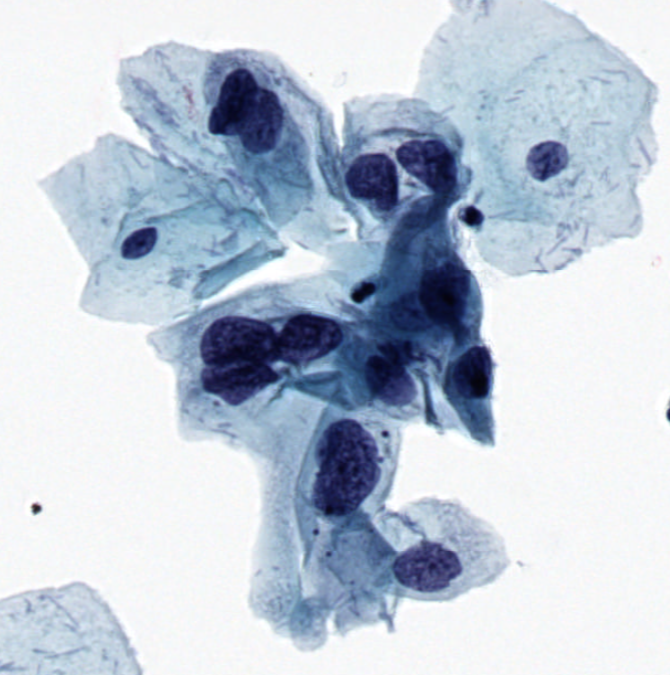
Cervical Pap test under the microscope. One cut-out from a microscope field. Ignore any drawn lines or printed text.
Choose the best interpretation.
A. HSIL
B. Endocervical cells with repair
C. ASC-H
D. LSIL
A. HSIL